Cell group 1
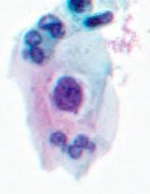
Cervical Pap test under the microscope.
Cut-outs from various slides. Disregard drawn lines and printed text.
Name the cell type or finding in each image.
Seen here: intermediate squamous cell(s) (category: normal cellular component).
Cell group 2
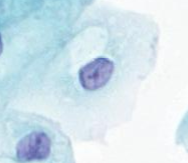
Intermediate squamous cell(s).
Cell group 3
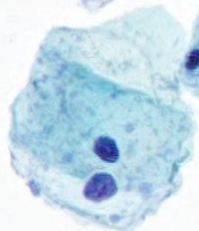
The finding here is intermediate squamous cell(s).